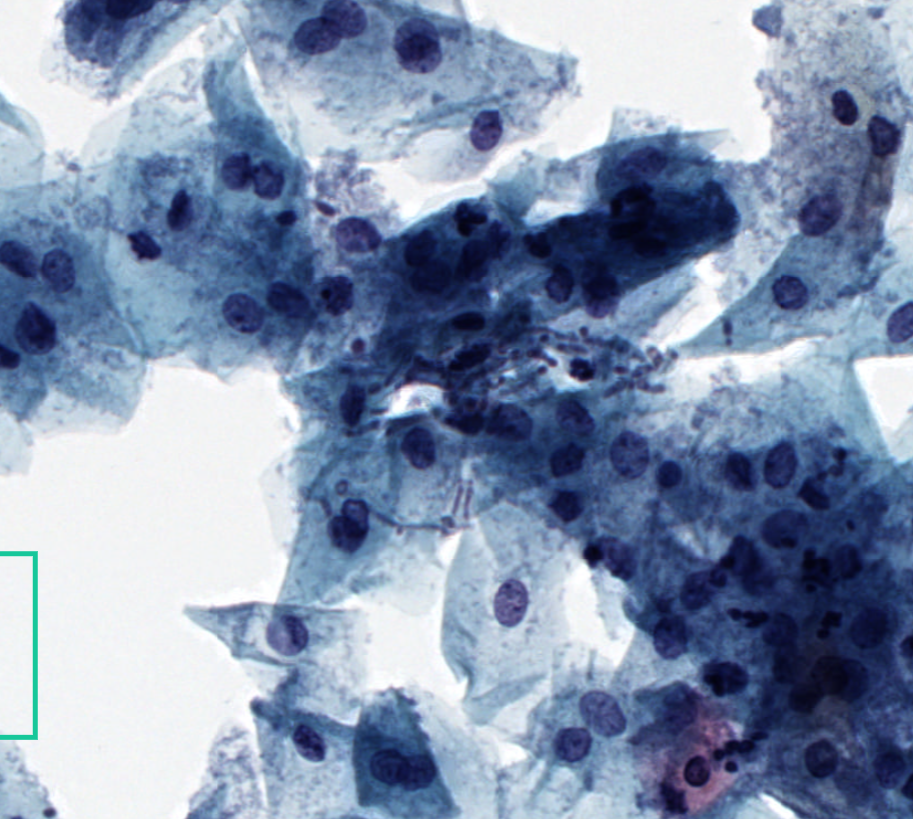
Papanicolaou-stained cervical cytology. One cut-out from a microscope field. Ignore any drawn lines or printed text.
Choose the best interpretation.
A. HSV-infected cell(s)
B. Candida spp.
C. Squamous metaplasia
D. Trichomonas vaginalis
B. Candida spp.